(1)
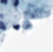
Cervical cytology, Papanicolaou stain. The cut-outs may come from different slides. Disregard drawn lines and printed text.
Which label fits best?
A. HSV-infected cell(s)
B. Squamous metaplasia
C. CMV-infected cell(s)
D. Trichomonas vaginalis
D. Trichomonas vaginalis
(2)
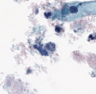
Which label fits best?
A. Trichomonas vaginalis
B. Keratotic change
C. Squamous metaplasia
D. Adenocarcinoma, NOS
A. Trichomonas vaginalis
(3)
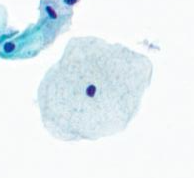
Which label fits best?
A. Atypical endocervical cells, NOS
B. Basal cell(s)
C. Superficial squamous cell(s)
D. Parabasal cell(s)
C. Superficial squamous cell(s)